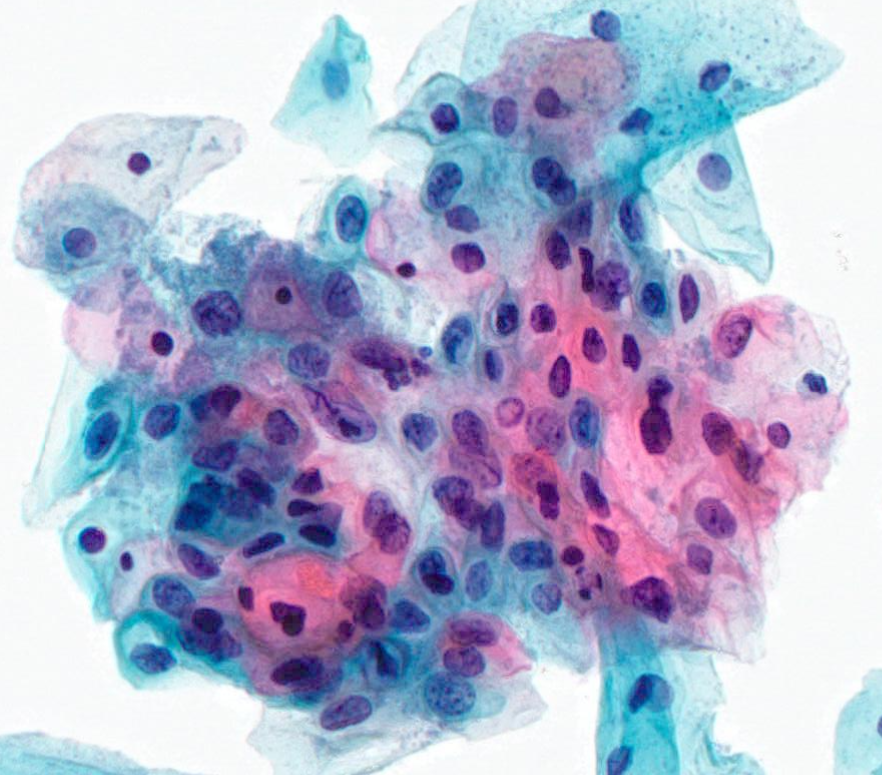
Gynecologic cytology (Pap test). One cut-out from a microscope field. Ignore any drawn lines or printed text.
{"finding": "HSIL", "category": "epithelial cell abnormality, squamous"}